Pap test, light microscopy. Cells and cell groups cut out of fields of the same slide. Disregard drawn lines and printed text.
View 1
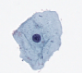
The finding here is intermediate squamous cell(s).
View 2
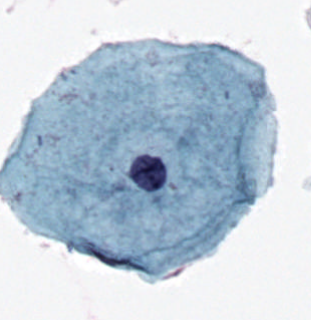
The finding here is intermediate squamous cell(s).
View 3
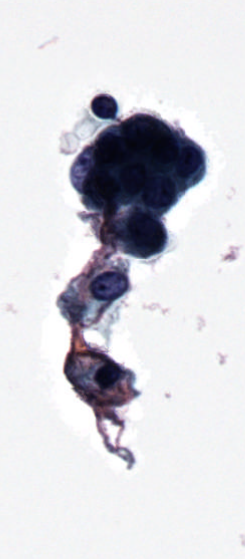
Atypical glandular cells, NOS. Category: epithelial cell abnormality, glandular.